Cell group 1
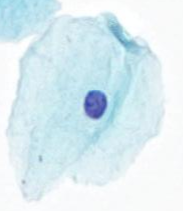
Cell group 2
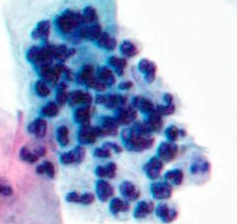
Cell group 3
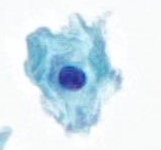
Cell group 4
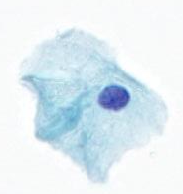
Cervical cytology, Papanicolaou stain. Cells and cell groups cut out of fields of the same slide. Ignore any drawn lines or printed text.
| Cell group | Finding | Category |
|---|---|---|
| 1 | intermediate squamous cell(s) | normal cellular component |
| 2 | polymorphonuclear neutrophil(s) | - |
| 3 | atypical squamous cells of undetermined significance (ASC-US) | epithelial cell abnormality, squamous |
| 4 | intermediate squamous cell(s) | normal cellular component |